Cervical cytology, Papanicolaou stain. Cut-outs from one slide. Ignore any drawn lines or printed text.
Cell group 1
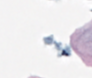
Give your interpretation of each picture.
Read as Trichomonas vaginalis.
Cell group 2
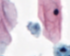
The finding here is Trichomonas vaginalis.